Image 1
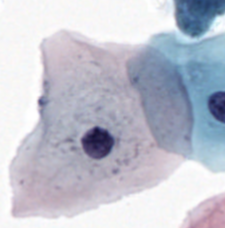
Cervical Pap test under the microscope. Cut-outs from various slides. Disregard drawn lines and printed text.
Finding: superficial squamous cell(s)
Category: normal cellular component
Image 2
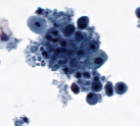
Finding: parabasal cell(s)
Category: normal cellular component
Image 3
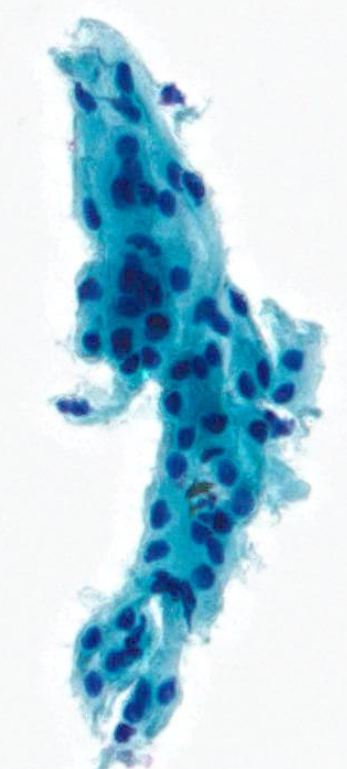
Finding: squamous metaplasia
Category: non-neoplastic finding
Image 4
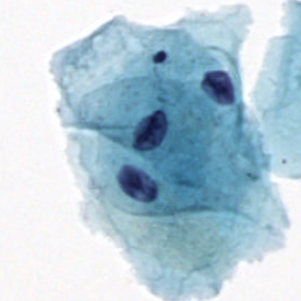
Finding: intermediate squamous cell(s)
Category: normal cellular component
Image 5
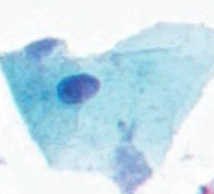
Finding: intermediate squamous cell(s)
Category: normal cellular component